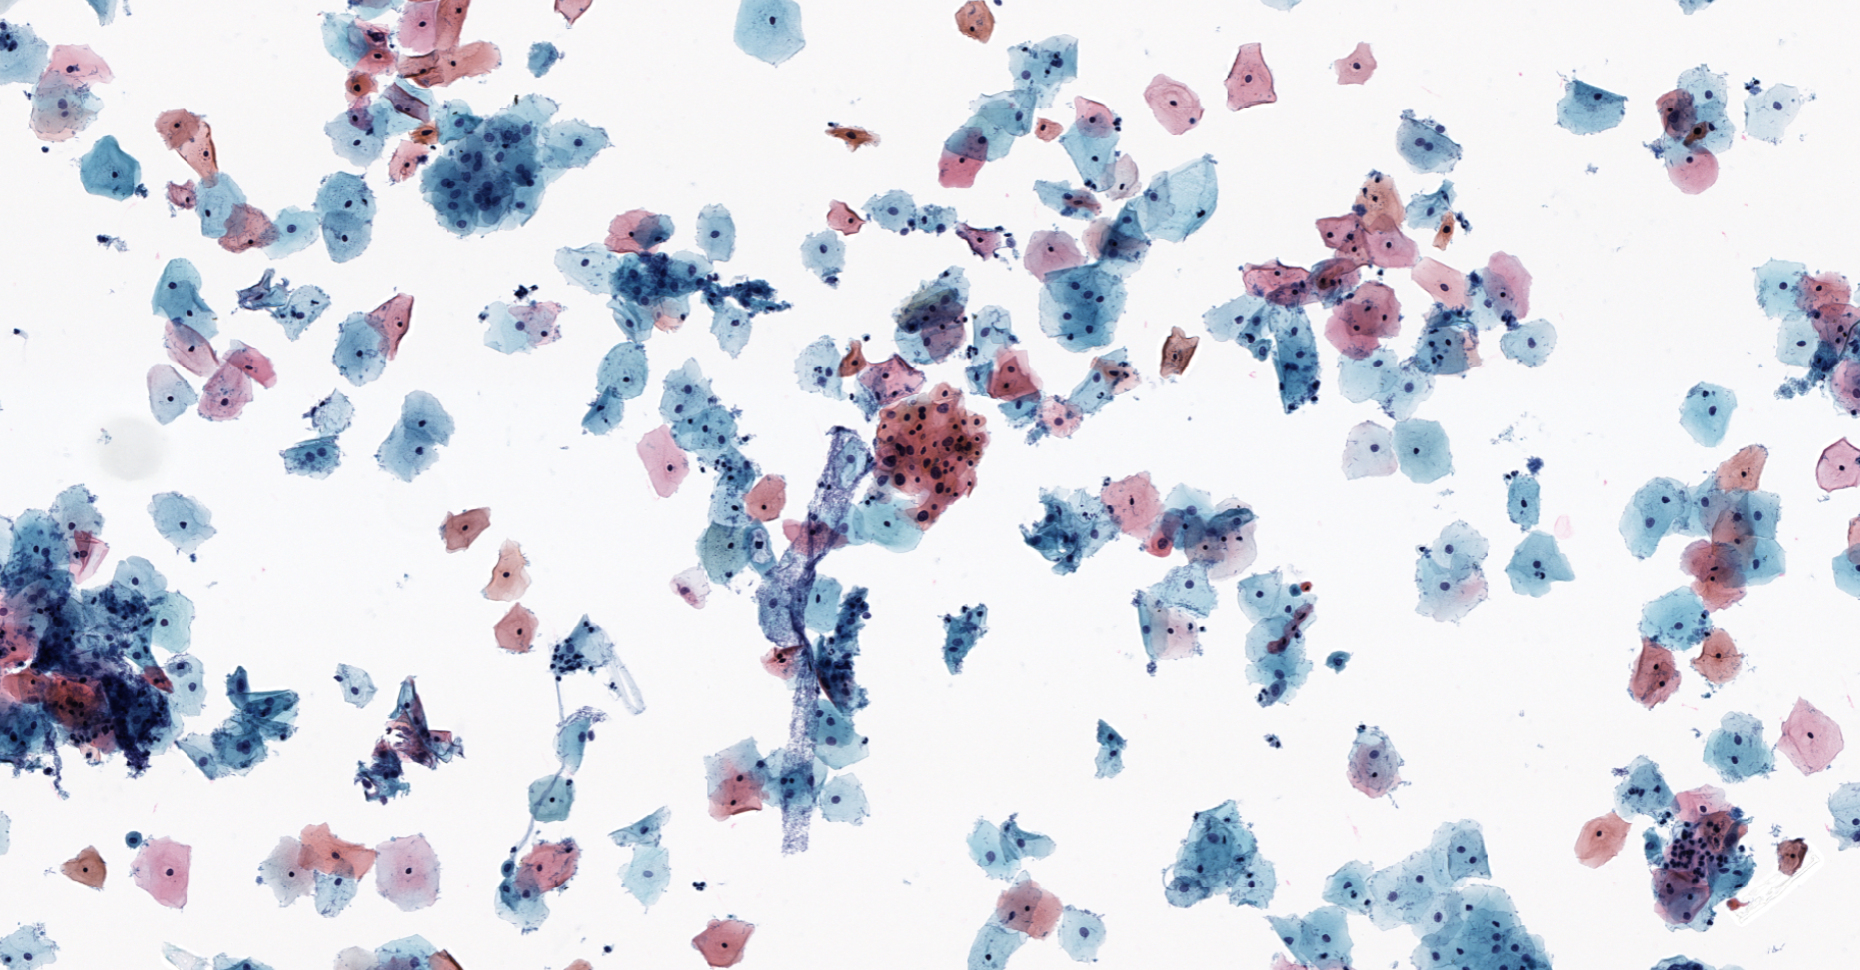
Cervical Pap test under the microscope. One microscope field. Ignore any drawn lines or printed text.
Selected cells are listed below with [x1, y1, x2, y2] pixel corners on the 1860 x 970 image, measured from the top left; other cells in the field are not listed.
- [112, 817, 158, 861]: parabasal cell(s)
- [494, 855, 528, 903]: parabasal cell(s)
- [843, 364, 1031, 552]: LSIL